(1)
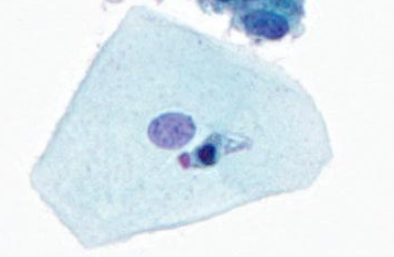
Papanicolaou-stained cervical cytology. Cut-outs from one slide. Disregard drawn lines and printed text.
{"finding": "intermediate squamous cell(s)", "category": "normal cellular component"}
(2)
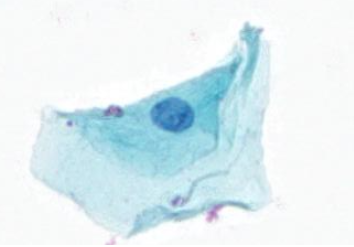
{"finding": "intermediate squamous cell(s)", "category": "normal cellular component"}